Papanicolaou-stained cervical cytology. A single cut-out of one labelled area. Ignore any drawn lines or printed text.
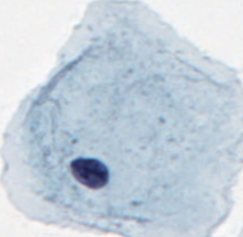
Read as intermediate squamous cell(s).